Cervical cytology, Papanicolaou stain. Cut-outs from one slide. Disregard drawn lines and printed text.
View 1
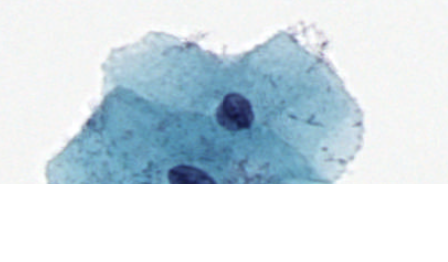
{"finding": "intermediate squamous cell(s)", "category": "normal cellular component"}
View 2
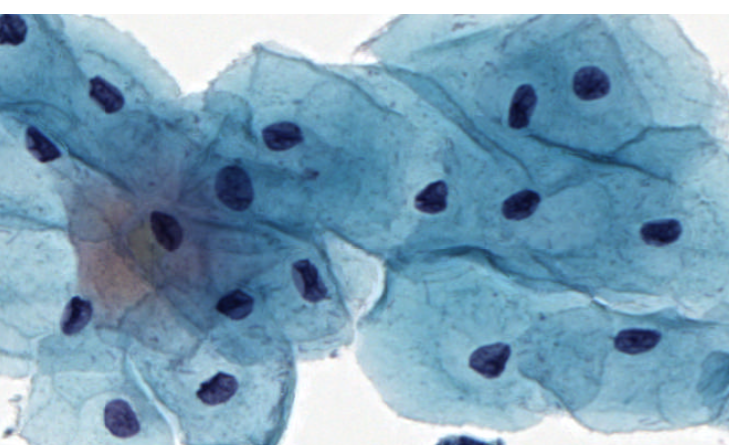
{"finding": "intermediate squamous cell(s)", "category": "normal cellular component"}
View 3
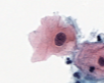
{"finding": "squamous cell(s) with repair", "category": "non-neoplastic finding"}
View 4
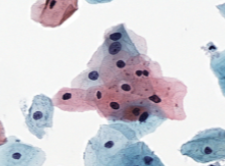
{"finding": "ASC-US", "category": "epithelial cell abnormality, squamous"}
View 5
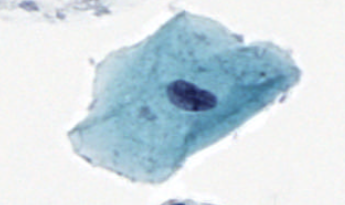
{"finding": "intermediate squamous cell(s)", "category": "normal cellular component"}
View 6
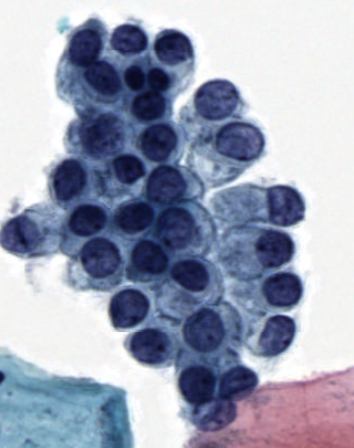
{"finding": "endocervical cell(s)", "category": "normal cellular component"}